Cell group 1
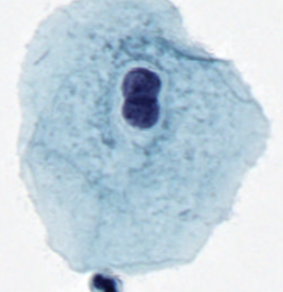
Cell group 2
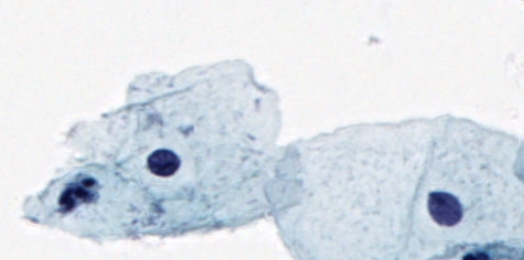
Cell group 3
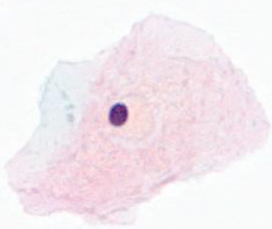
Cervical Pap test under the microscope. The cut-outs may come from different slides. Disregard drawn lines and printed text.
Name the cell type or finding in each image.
Cell group 1: intermediate squamous cell(s)
Cell group 2: intermediate squamous cell(s)
Cell group 3: superficial squamous cell(s)